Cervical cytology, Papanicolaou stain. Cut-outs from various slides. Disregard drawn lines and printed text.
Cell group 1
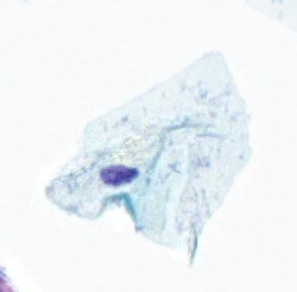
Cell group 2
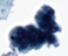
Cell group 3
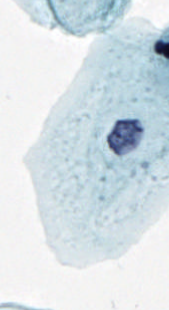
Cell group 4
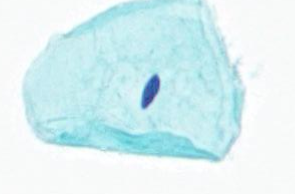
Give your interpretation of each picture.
Cell group 1: atypical squamous cells of undetermined significance (ASC-US)
Cell group 2: endocervical glandular cell(s)
Cell group 3: intermediate squamous cell(s)
Cell group 4: superficial squamous cell(s)